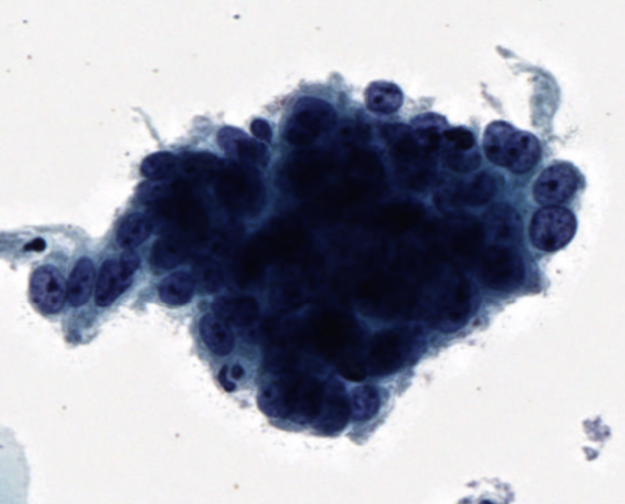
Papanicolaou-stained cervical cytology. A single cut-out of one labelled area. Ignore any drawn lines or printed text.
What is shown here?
Interpretation: high-grade squamous intraepithelial lesion (HSIL).